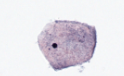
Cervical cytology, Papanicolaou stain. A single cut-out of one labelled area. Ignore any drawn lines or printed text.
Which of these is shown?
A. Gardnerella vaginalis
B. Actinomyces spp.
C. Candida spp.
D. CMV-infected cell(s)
A. Gardnerella vaginalis